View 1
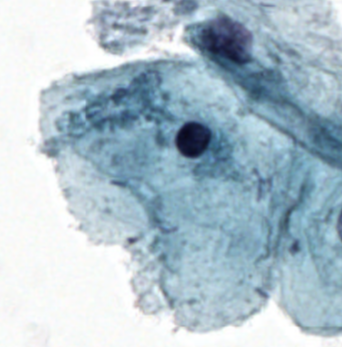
Papanicolaou-stained cervical cytology.
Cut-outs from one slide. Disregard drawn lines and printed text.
Finding: superficial squamous cell(s)
Category: normal cellular component
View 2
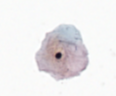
Finding: superficial squamous cell(s)
Category: normal cellular component
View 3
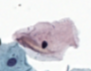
Finding: superficial squamous cell(s)
Category: normal cellular component
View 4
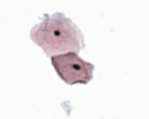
Finding: superficial squamous cell(s)
Category: normal cellular component
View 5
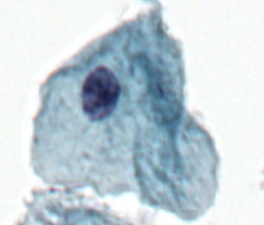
Finding: intermediate squamous cell(s)
Category: normal cellular component